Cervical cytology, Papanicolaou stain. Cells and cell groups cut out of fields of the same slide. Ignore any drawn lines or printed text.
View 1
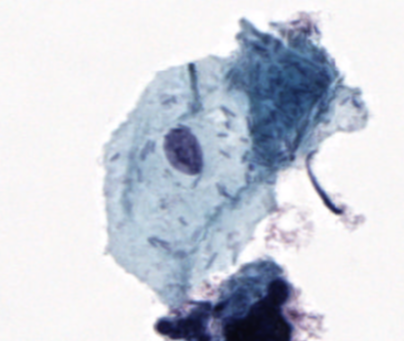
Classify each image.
Interpretation: intermediate squamous cell(s).
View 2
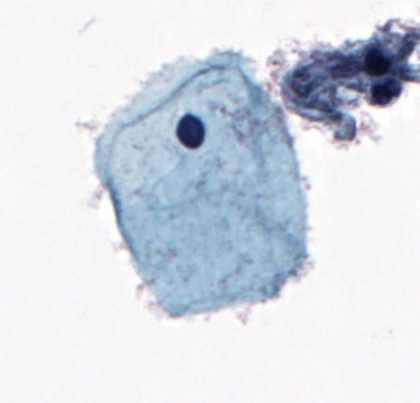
Superficial squamous cell(s).
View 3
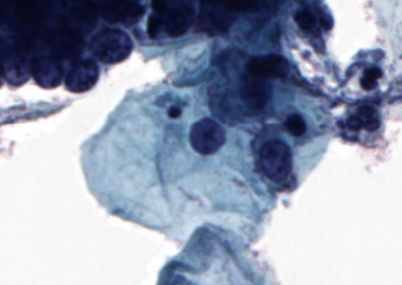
Seen here: intermediate squamous cell(s) (category: normal cellular component).